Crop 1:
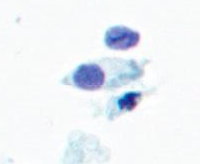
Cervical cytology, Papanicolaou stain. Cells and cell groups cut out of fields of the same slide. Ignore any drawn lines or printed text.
Finding: endocervical glandular cell(s)
Category: normal cellular component
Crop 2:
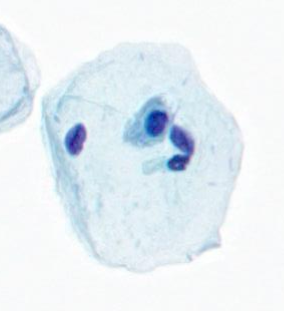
Finding: superficial squamous cell(s)
Category: normal cellular component
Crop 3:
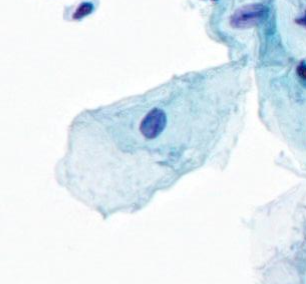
Finding: superficial squamous cell(s)
Category: normal cellular component
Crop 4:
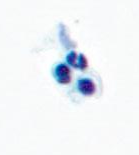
Finding: polymorphonuclear neutrophil(s)